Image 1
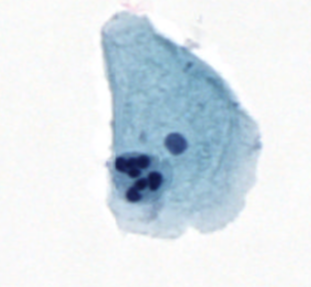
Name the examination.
Cervical cytology, Papanicolaou stain.
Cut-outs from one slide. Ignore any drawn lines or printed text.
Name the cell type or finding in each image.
Superficial squamous cell(s).
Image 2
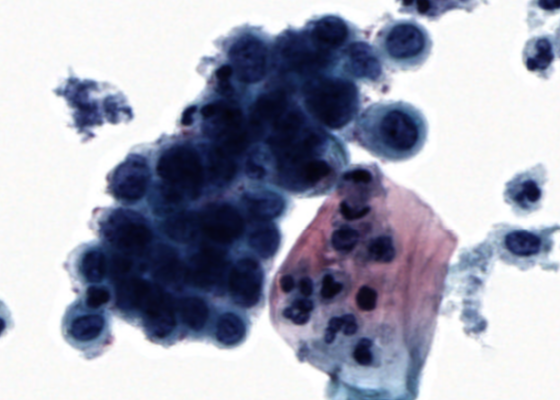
This shows ASC-H.
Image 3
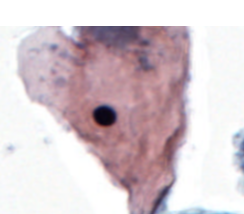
Interpretation: superficial squamous cell(s).
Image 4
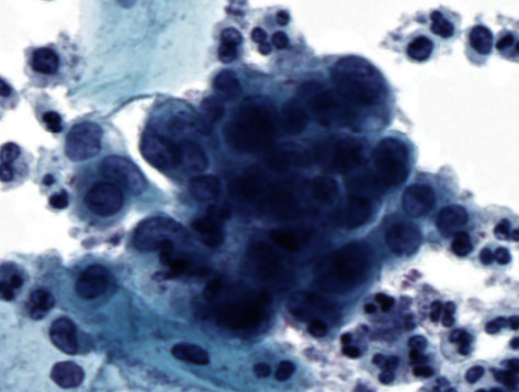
Interpretation: ASC-H.